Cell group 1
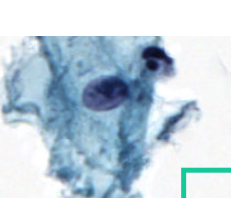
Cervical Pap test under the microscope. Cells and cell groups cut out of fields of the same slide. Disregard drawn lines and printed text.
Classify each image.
Intermediate squamous cell(s). Category: normal cellular component.
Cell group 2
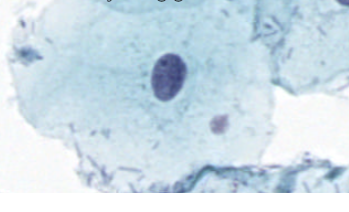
Seen here: intermediate squamous cell(s) (category: normal cellular component).
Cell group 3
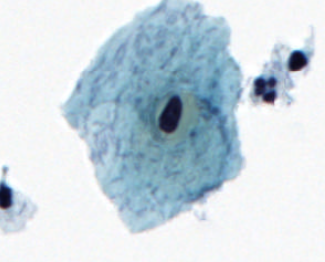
Seen here: superficial squamous cell(s) (category: normal cellular component).
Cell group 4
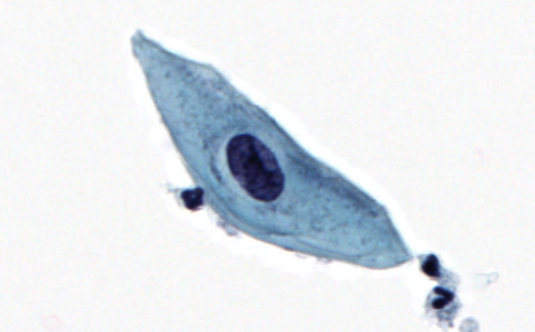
The finding here is atypical squamous cells of undetermined significance (ASC-US).
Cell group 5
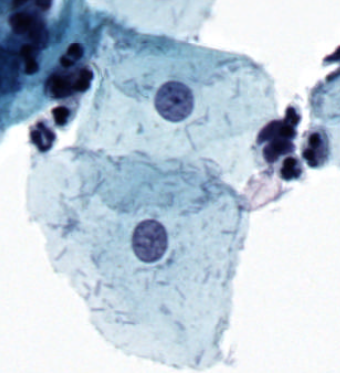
Intermediate squamous cell(s).
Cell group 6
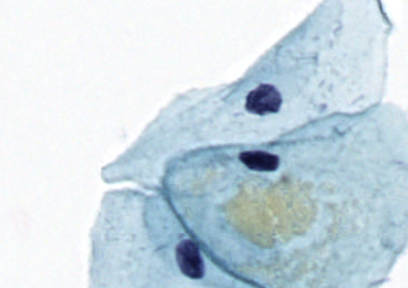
Intermediate squamous cell(s).